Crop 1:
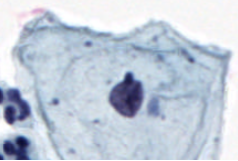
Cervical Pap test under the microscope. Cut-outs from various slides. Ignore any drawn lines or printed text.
The finding here is intermediate squamous cell(s).
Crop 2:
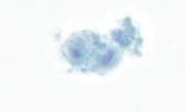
Interpretation: Trichomonas vaginalis.
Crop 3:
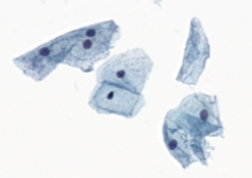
Intermediate squamous cell(s).
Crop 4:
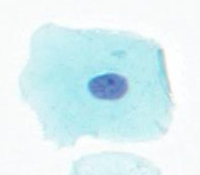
The finding here is intermediate squamous cell(s).
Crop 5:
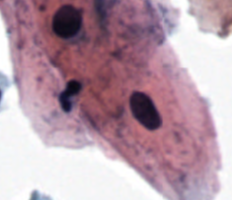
Superficial squamous cell(s). Category: normal cellular component.